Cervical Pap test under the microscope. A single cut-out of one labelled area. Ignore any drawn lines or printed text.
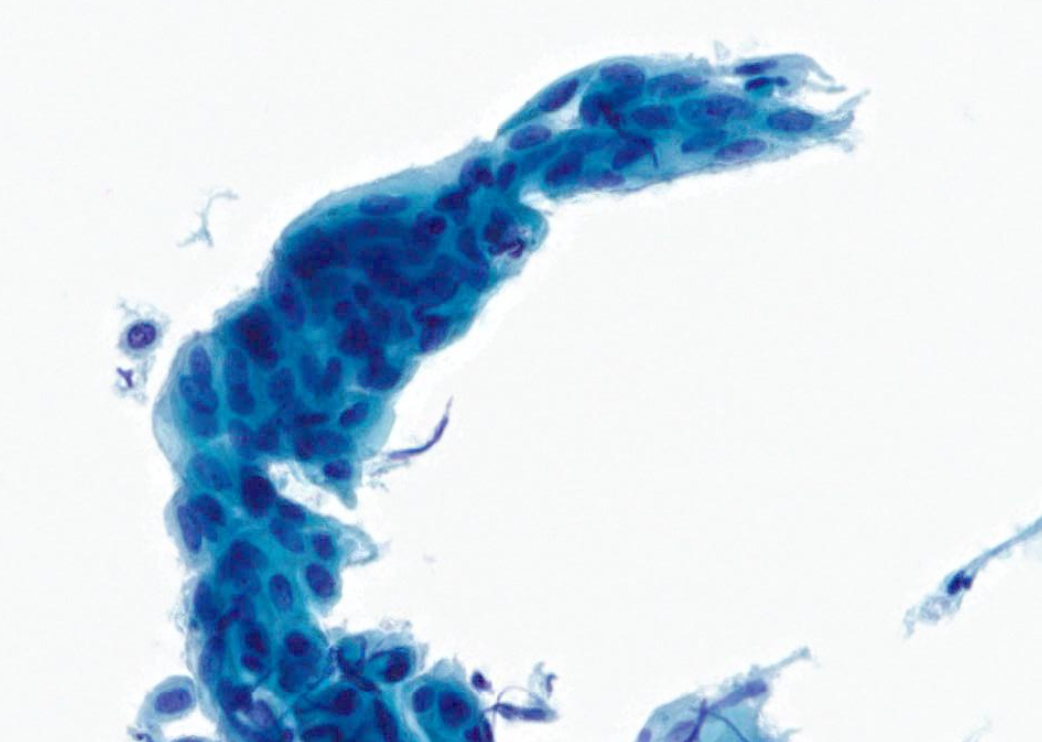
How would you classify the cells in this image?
Parabasal cell(s). Category: normal cellular component.